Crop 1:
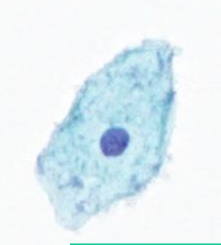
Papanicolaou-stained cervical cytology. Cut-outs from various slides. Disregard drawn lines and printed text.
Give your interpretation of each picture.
Read as intermediate squamous cell(s).
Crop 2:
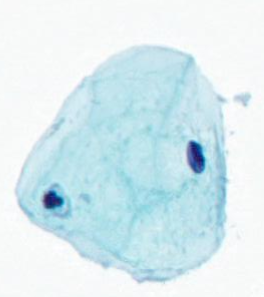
Read as superficial squamous cell(s).
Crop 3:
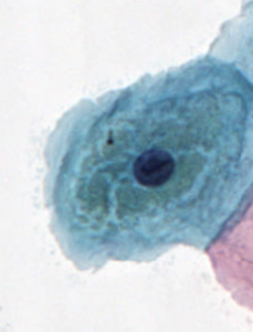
Interpretation: intermediate squamous cell(s).
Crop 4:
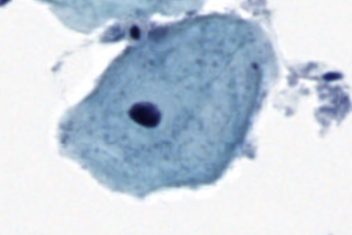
Read as superficial squamous cell(s).